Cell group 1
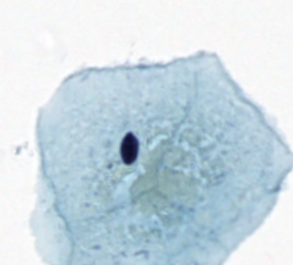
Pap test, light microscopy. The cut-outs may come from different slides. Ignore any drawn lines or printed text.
Finding: superficial squamous cell(s)
Category: normal cellular component
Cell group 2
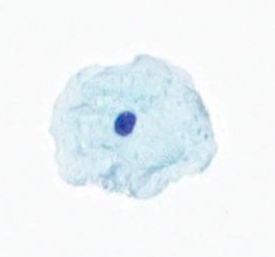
Finding: superficial squamous cell(s)
Category: normal cellular component
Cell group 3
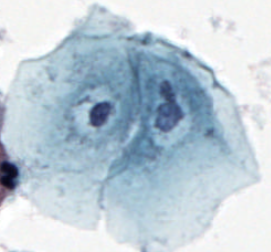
Finding: squamous cell(s) with a perinuclear halo
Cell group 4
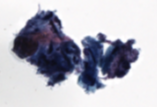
Finding: shift in flora suggestive of bacterial vaginosis
Category: organism
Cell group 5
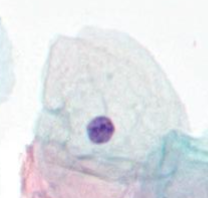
Finding: intermediate squamous cell(s)
Category: normal cellular component
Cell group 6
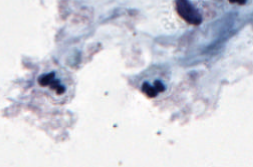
Finding: neutrophil(s)
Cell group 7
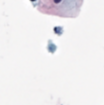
Finding: Trichomonas vaginalis
Category: organism
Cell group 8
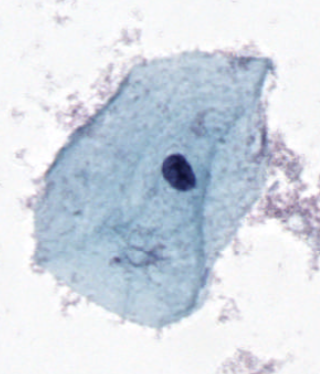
Finding: intermediate squamous cell(s)
Category: normal cellular component